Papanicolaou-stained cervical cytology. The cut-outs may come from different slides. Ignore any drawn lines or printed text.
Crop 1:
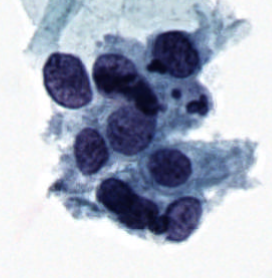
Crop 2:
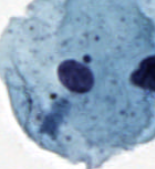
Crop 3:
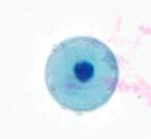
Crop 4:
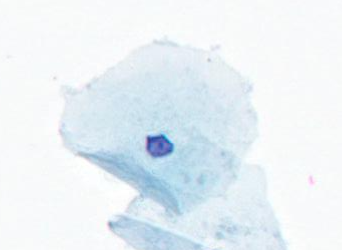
Crop 1: HSIL
Crop 2: intermediate squamous cell(s)
Crop 3: squamous metaplasia
Crop 4: intermediate squamous cell(s)